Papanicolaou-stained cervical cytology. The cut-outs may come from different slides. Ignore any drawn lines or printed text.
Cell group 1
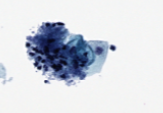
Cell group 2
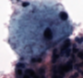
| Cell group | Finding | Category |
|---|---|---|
| 1 | polymorphonuclear neutrophil(s) | - |
| 2 | Gardnerella vaginalis (shift in flora suggestive of bacterial vaginosis) | organism |